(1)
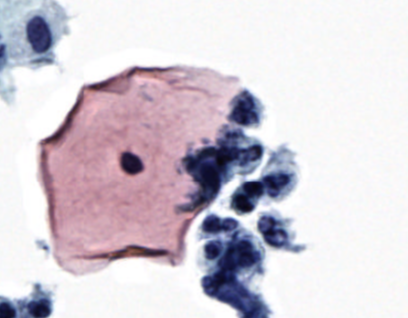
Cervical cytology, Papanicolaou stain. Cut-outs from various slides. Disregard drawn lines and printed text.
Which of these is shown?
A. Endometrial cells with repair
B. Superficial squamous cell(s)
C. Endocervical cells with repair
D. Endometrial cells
B. Superficial squamous cell(s)
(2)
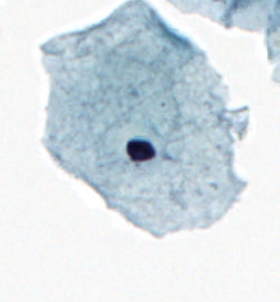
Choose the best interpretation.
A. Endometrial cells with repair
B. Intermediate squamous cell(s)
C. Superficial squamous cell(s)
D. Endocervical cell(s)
C. Superficial squamous cell(s)